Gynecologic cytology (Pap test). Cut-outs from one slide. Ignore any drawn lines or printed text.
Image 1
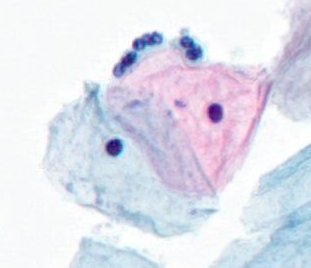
This shows superficial squamous cell(s).
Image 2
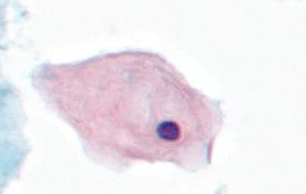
The finding here is superficial squamous cell(s).
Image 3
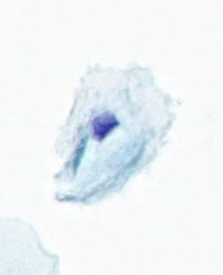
The finding here is intermediate squamous cell(s).
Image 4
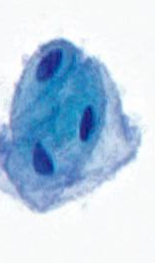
Interpretation: ASC-US.
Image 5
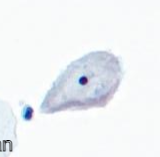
Seen here: superficial squamous cell(s) (category: normal cellular component).
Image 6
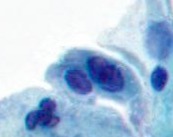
ASC-H. Category: epithelial cell abnormality, squamous.